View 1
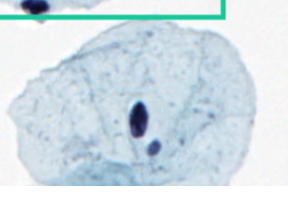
Gynecologic cytology (Pap test).
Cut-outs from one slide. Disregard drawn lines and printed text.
Interpretation: superficial squamous cell(s).
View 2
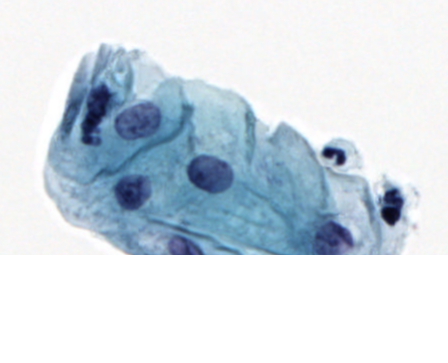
Interpretation: intermediate squamous cell(s).
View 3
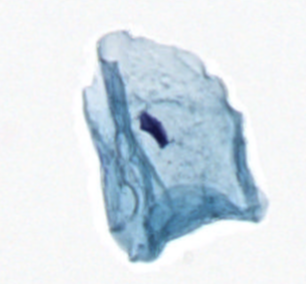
This shows superficial squamous cell(s).
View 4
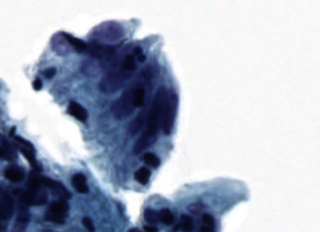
Seen here: endocervical glandular cell(s) (category: normal cellular component).